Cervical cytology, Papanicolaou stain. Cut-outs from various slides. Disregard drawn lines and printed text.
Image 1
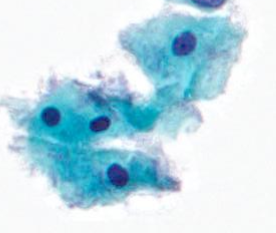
The finding here is intermediate squamous cell(s).
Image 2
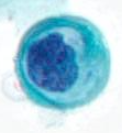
The finding here is HSIL.
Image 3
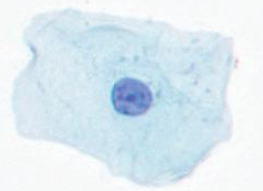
The finding here is intermediate squamous cell(s).
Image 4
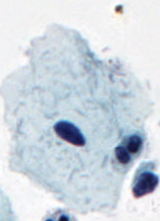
Read as intermediate squamous cell(s).
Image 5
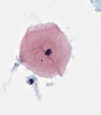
Seen here: superficial squamous cell(s) (category: normal cellular component).
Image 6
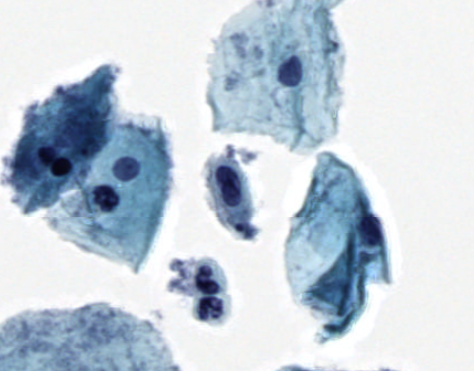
Seen here: ASC-US (category: epithelial cell abnormality, squamous).